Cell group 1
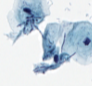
Papanicolaou-stained cervical cytology.
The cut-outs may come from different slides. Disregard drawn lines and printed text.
Candida spp. Category: organism.
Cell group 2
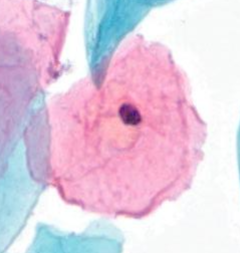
Seen here: superficial squamous cell(s) (category: normal cellular component).